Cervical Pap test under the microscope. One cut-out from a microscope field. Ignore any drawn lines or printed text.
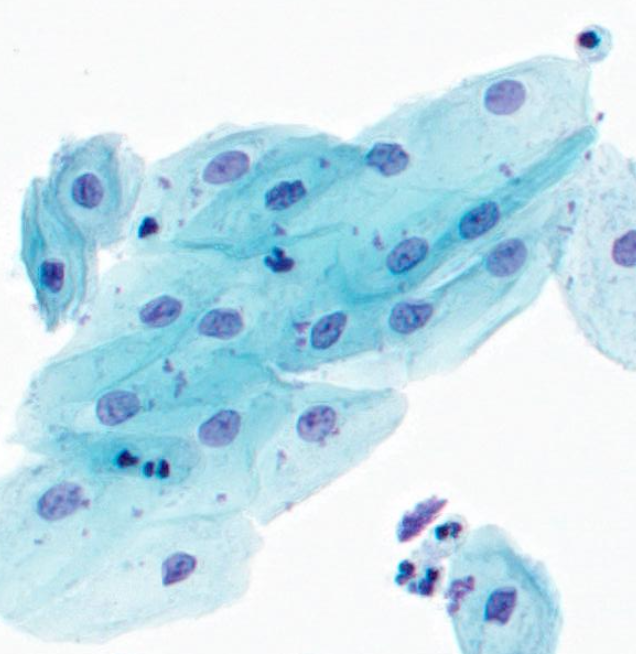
Squamous cell(s) with repair. Category: non-neoplastic finding.